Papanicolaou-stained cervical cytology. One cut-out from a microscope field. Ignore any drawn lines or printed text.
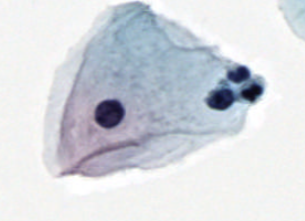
Finding: superficial squamous cell(s)
Category: normal cellular component